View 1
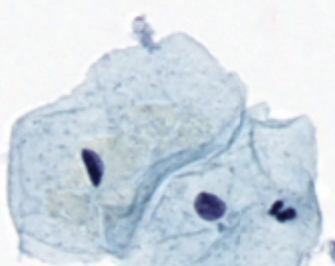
Papanicolaou-stained cervical cytology.
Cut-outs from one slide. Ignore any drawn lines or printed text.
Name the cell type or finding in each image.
Interpretation: intermediate squamous cell(s).
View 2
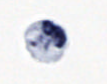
Read as neutrophil(s).